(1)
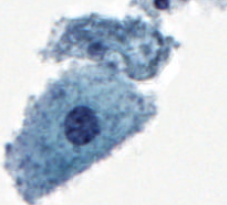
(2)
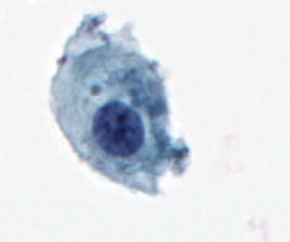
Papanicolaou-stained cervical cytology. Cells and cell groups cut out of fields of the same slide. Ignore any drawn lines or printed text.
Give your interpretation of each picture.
Image 1: Gardnerella vaginalis
Image 2: squamous cell(s) with repair